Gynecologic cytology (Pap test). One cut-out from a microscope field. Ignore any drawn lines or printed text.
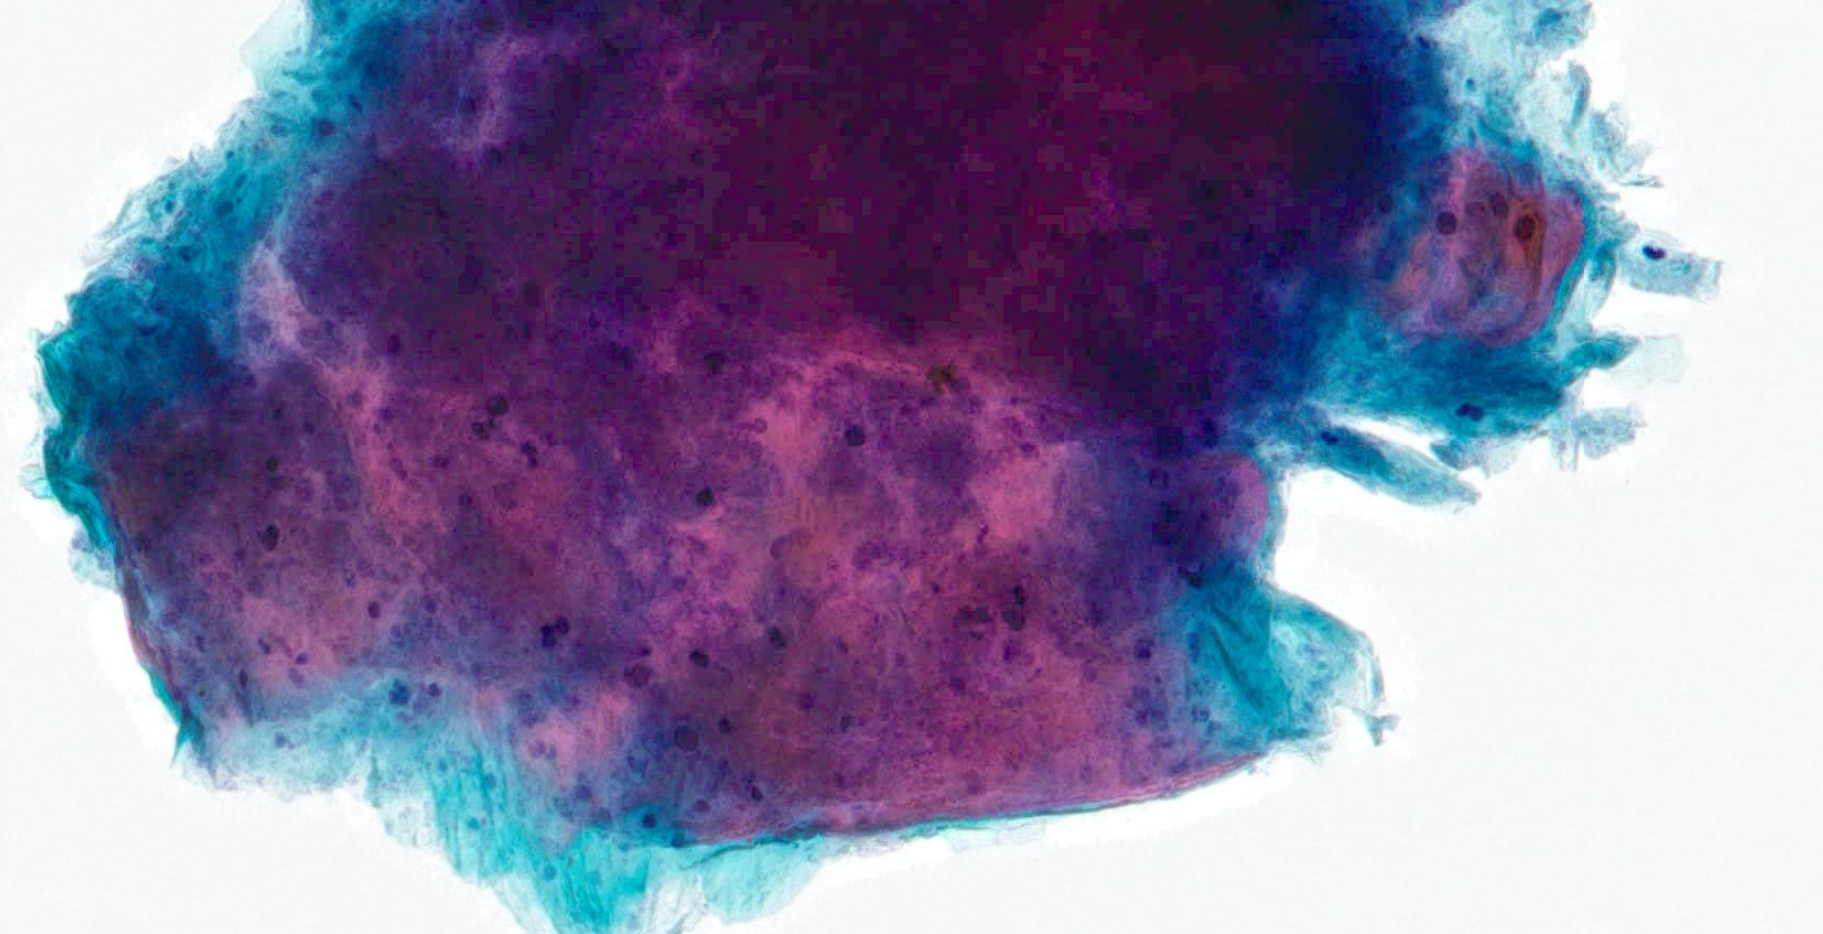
Interpretation: superficial squamous cell(s).